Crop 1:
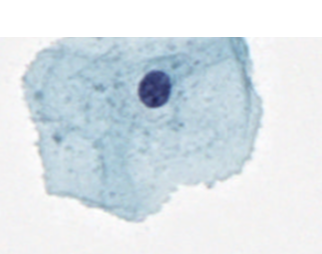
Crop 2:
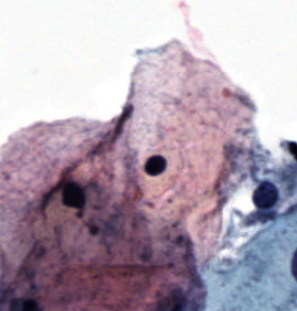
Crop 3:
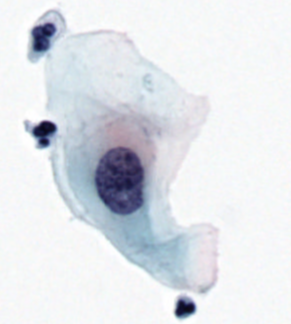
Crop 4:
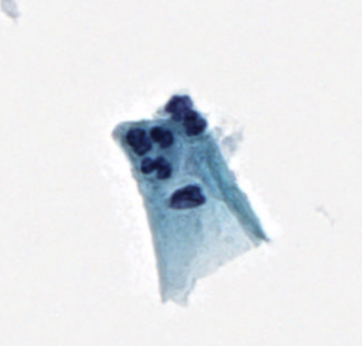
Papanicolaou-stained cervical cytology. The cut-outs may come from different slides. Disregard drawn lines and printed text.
{"crop_1": "intermediate squamous cell(s)", "crop_2": "superficial squamous cell(s)", "crop_3": "LSIL", "crop_4": "intermediate squamous cell(s)"}